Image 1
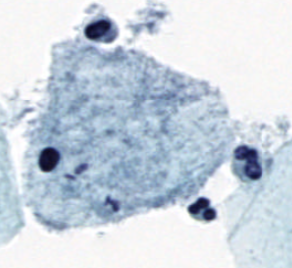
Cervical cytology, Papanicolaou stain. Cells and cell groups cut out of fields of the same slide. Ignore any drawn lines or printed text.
Finding: shift in flora suggestive of bacterial vaginosis
Category: organism
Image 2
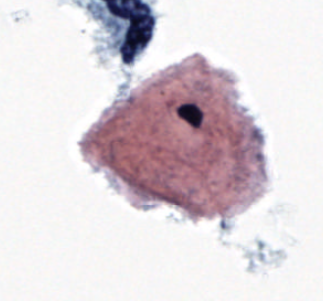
Finding: superficial squamous cell(s)
Category: normal cellular component
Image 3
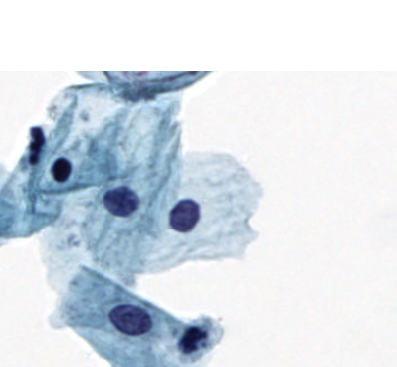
Finding: intermediate squamous cell(s)
Category: normal cellular component
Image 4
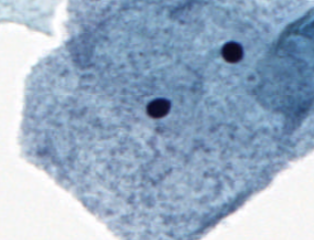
Finding: shift in flora suggestive of bacterial vaginosis
Category: organism
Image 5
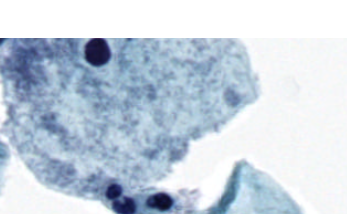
Finding: shift in flora suggestive of bacterial vaginosis
Category: organism
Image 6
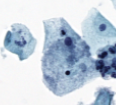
Finding: shift in flora suggestive of bacterial vaginosis
Category: organism
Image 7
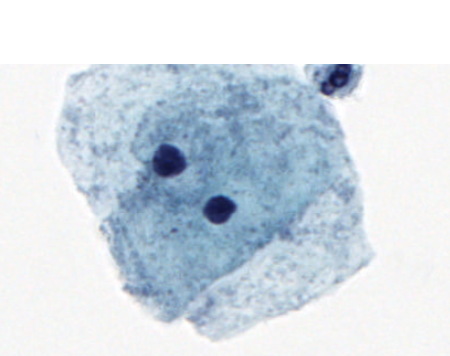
Finding: shift in flora suggestive of bacterial vaginosis
Category: organism
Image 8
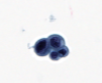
Finding: ASC-H
Category: epithelial cell abnormality, squamous